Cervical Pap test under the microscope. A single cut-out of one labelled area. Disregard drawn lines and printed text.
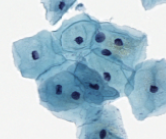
Intermediate squamous cell(s).